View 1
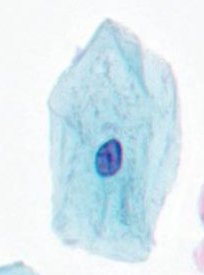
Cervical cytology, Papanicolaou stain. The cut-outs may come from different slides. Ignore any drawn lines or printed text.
The finding here is intermediate squamous cell(s).
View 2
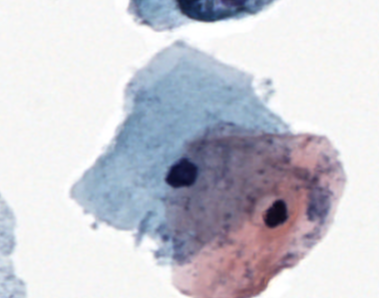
Seen here: superficial squamous cell(s) (category: normal cellular component).
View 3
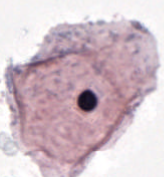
This shows superficial squamous cell(s).